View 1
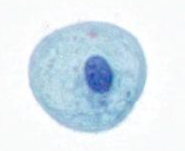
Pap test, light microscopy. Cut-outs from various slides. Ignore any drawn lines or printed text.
Finding: parabasal cell(s)
Category: normal cellular component
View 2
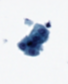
Finding: squamous metaplasia
Category: non-neoplastic finding
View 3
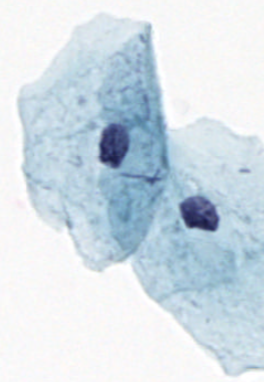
Finding: intermediate squamous cell(s)
Category: normal cellular component